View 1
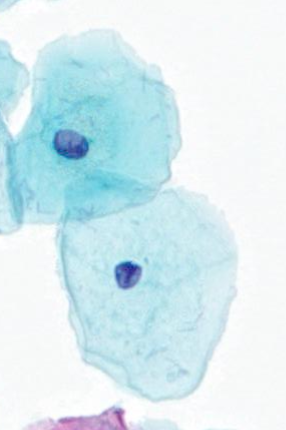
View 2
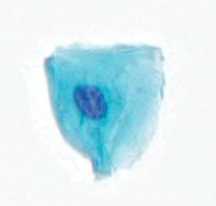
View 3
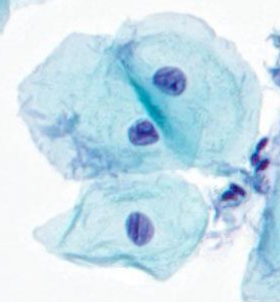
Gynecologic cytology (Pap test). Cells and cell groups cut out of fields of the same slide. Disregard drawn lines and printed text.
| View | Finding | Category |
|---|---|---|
| 1 | intermediate squamous cell(s) | normal cellular component |
| 2 | intermediate squamous cell(s) | normal cellular component |
| 3 | intermediate squamous cell(s) | normal cellular component |